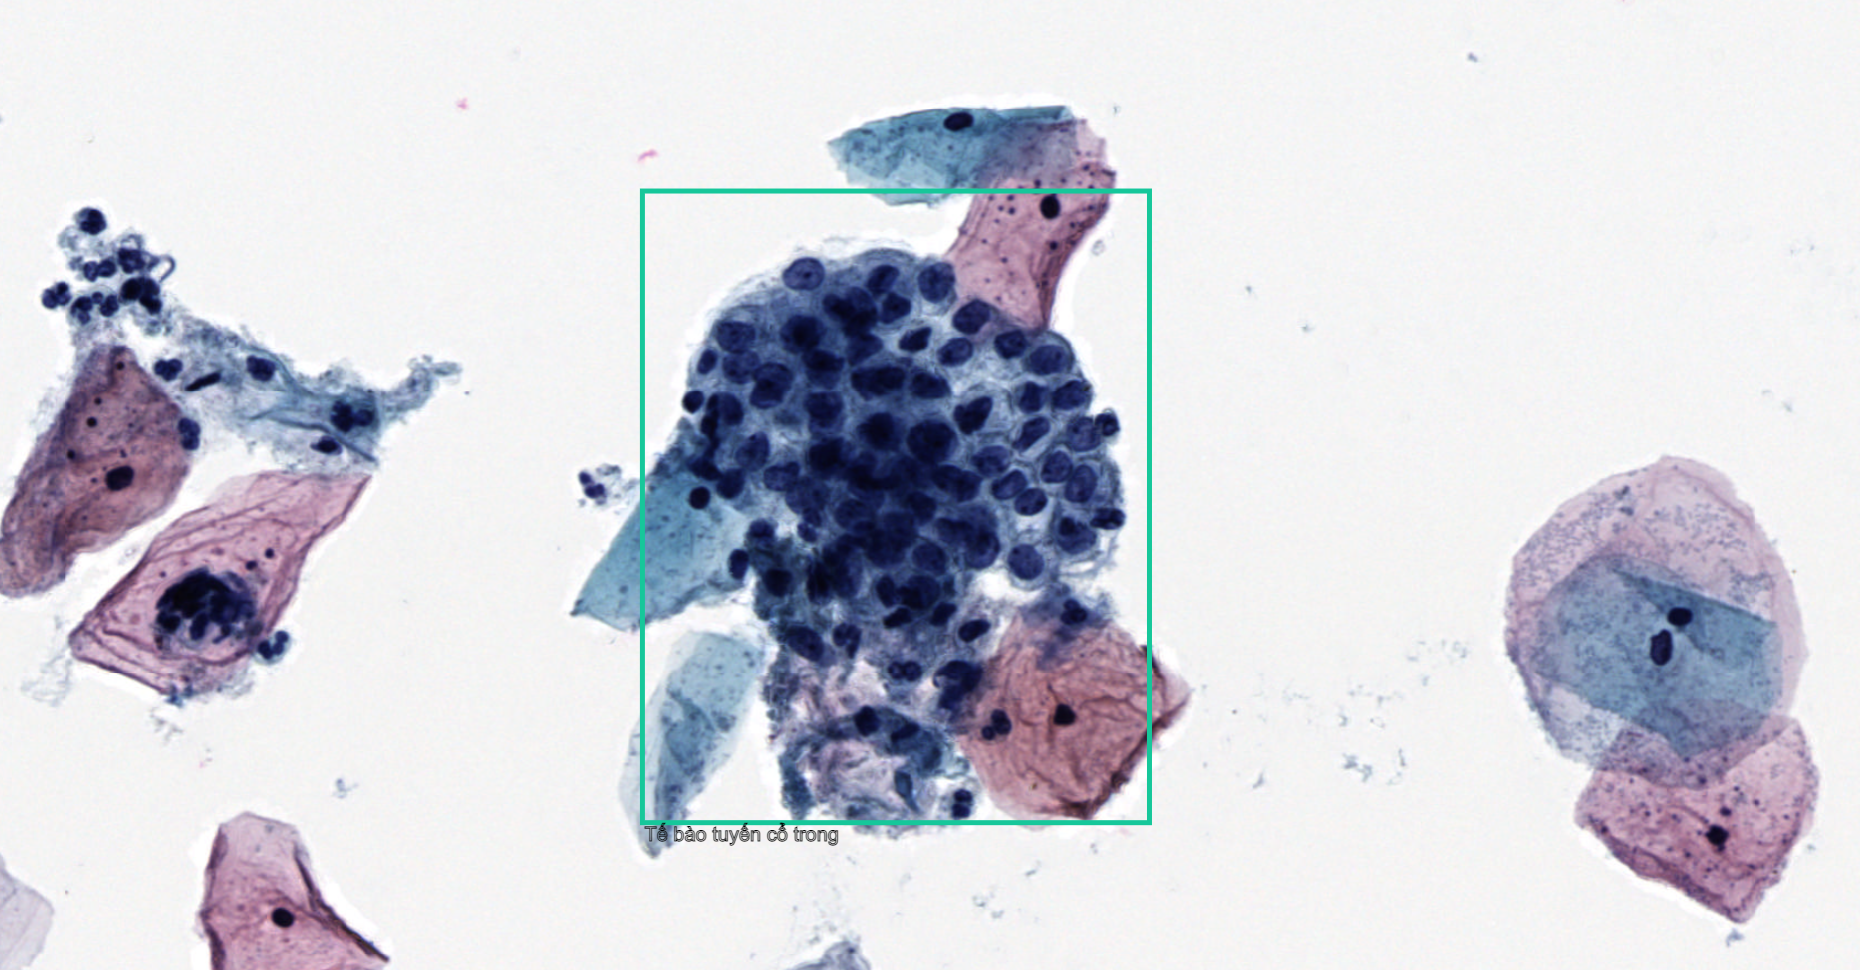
Pap test, light microscopy.
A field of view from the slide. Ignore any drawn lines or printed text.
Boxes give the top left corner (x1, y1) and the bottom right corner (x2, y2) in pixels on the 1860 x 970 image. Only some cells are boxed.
Superficial squamous cell(s) at x1=0, y1=296, x2=245, y2=593
Polymorphonuclear neutrophil(s) at x1=26, y1=180, x2=207, y2=337
Superficial squamous cell(s) at x1=109, y1=772, x2=406, y2=970
Polymorphonuclear neutrophil(s) at x1=535, y1=421, x2=662, y2=543
Endocervical cell(s) at x1=642, y1=191, x2=1149, y2=823
Polymorphonuclear neutrophil(s) at x1=968, y1=676, x2=1066, y2=777
Superficial squamous cell(s) at x1=1438, y1=405, x2=1860, y2=939